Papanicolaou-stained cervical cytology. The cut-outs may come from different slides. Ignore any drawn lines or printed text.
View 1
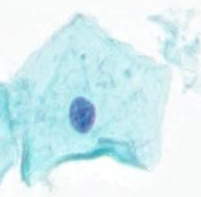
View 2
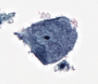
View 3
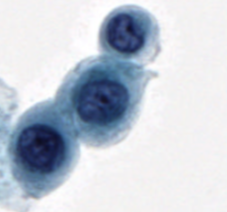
{"view_1": "intermediate squamous cell(s)", "view_2": "Gardnerella vaginalis", "view_3": "squamous metaplasia"}